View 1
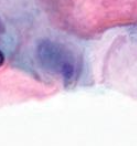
Cervical cytology, Papanicolaou stain.
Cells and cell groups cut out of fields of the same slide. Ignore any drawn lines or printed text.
Seen here: Trichomonas vaginalis (category: organism).
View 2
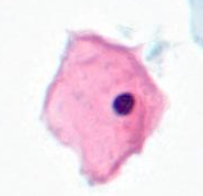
Seen here: superficial squamous cell(s) (category: normal cellular component).
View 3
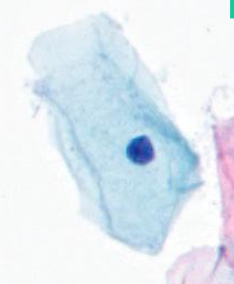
Intermediate squamous cell(s). Category: normal cellular component.